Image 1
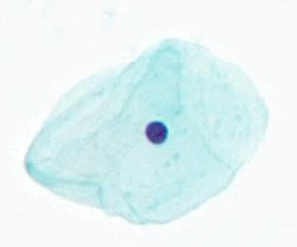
Papanicolaou-stained cervical cytology.
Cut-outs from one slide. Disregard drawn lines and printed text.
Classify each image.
Interpretation: superficial squamous cell(s).
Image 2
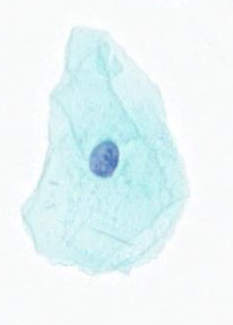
This shows intermediate squamous cell(s).
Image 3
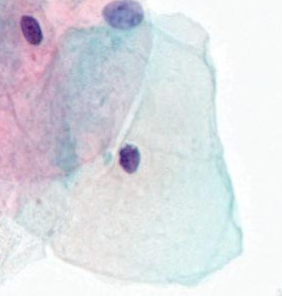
Seen here: superficial squamous cell(s) (category: normal cellular component).
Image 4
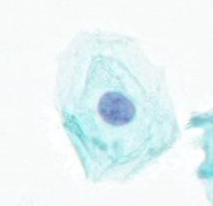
Interpretation: intermediate squamous cell(s).
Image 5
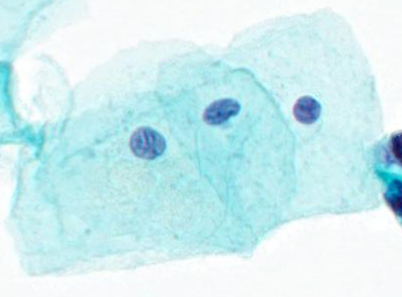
Intermediate squamous cell(s).
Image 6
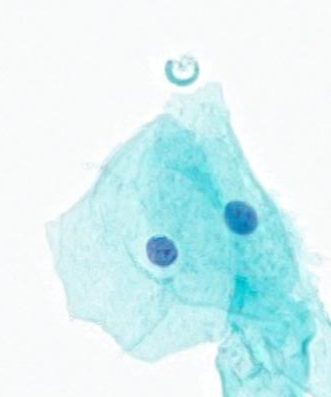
Intermediate squamous cell(s). Category: normal cellular component.